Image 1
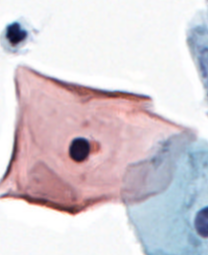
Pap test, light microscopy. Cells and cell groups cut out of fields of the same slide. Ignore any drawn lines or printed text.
{"finding": "superficial squamous cell(s)", "category": "normal cellular component"}
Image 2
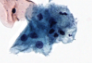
{"finding": "ASC-US", "category": "epithelial cell abnormality, squamous"}
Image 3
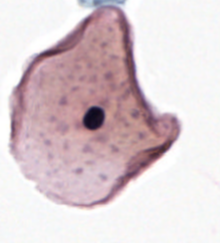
{"finding": "superficial squamous cell(s)", "category": "normal cellular component"}
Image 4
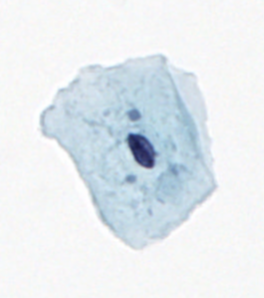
{"finding": "intermediate squamous cell(s)", "category": "normal cellular component"}